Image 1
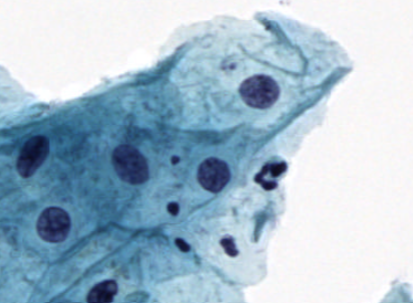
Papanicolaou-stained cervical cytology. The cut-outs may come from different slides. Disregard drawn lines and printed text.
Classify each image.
Seen here: intermediate squamous cell(s) (category: normal cellular component).
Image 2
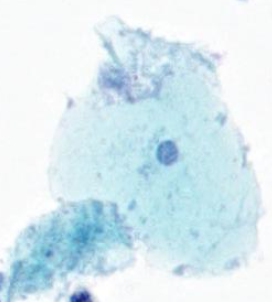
Interpretation: Gardnerella vaginalis.
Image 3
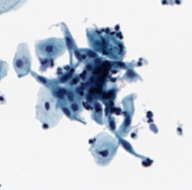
Endocervical cell(s). Category: normal cellular component.
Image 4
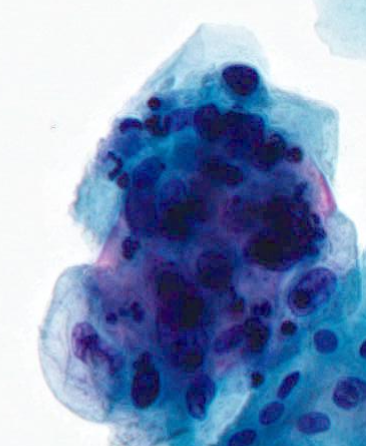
Low-grade squamous intraepithelial lesion (LSIL).
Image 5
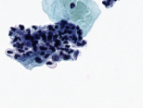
The finding here is neutrophil(s).